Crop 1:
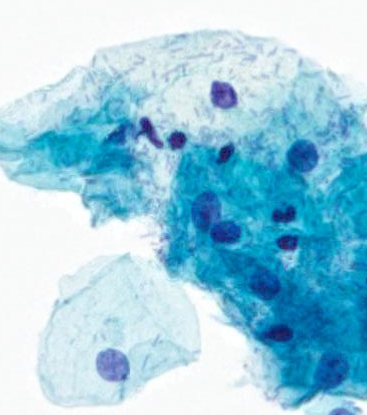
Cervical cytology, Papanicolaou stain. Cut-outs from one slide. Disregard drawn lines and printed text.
Finding: intermediate squamous cell(s)
Category: normal cellular component
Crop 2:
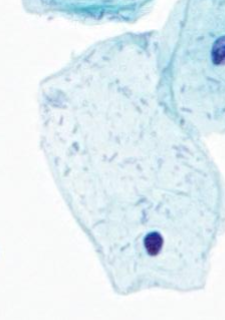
Finding: superficial squamous cell(s)
Category: normal cellular component
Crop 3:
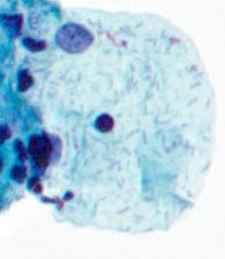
Finding: superficial squamous cell(s)
Category: normal cellular component
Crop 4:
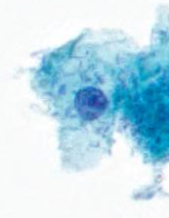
Finding: shift in flora suggestive of bacterial vaginosis
Category: organism
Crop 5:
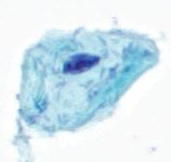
Finding: superficial squamous cell(s)
Category: normal cellular component
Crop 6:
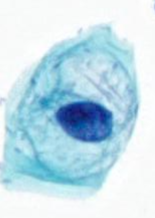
Finding: low-grade squamous intraepithelial lesion (LSIL)
Category: epithelial cell abnormality, squamous